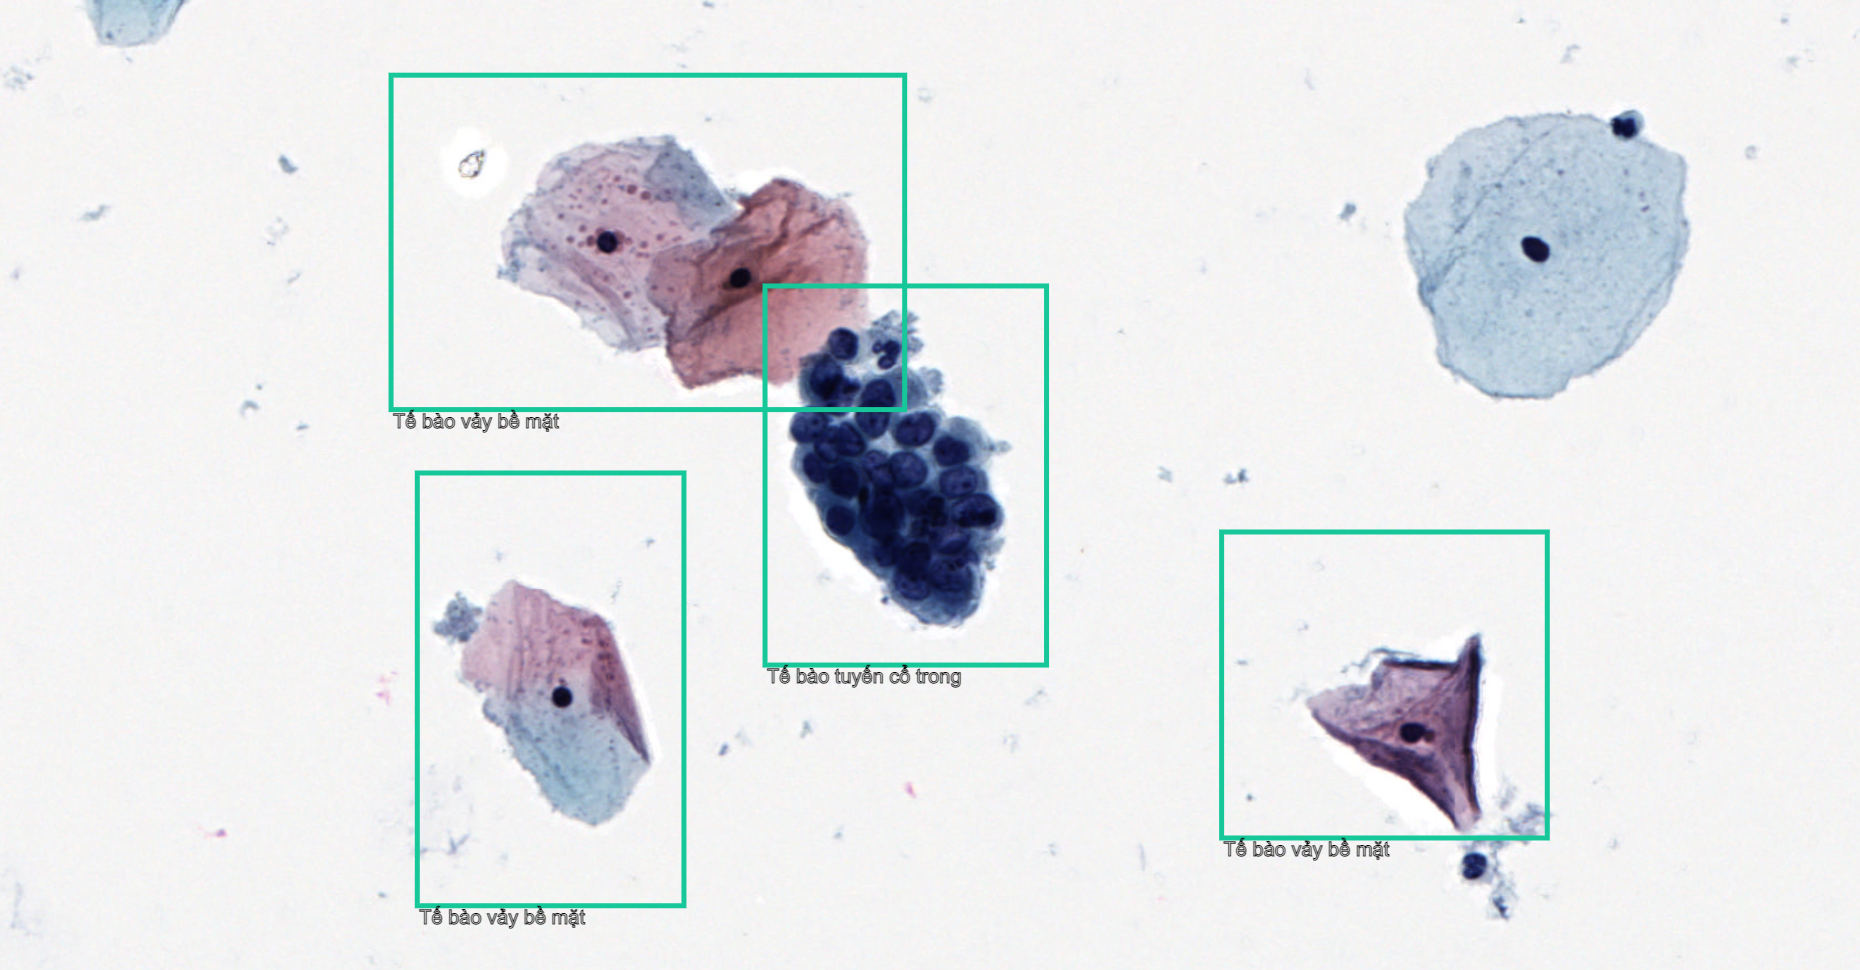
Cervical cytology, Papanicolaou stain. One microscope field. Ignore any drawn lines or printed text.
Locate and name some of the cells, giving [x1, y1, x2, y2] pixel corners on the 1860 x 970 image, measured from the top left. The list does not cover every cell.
- [391, 75, 905, 410]: superficial squamous cell(s)
- [417, 473, 684, 906]: superficial squamous cell(s)
- [765, 286, 1047, 665]: endocervical glandular cell(s)
- [850, 300, 940, 386]: polymorphonuclear neutrophil(s)
- [1222, 532, 1547, 838]: superficial squamous cell(s)
- [1595, 62, 1692, 174]: polymorphonuclear neutrophil(s)